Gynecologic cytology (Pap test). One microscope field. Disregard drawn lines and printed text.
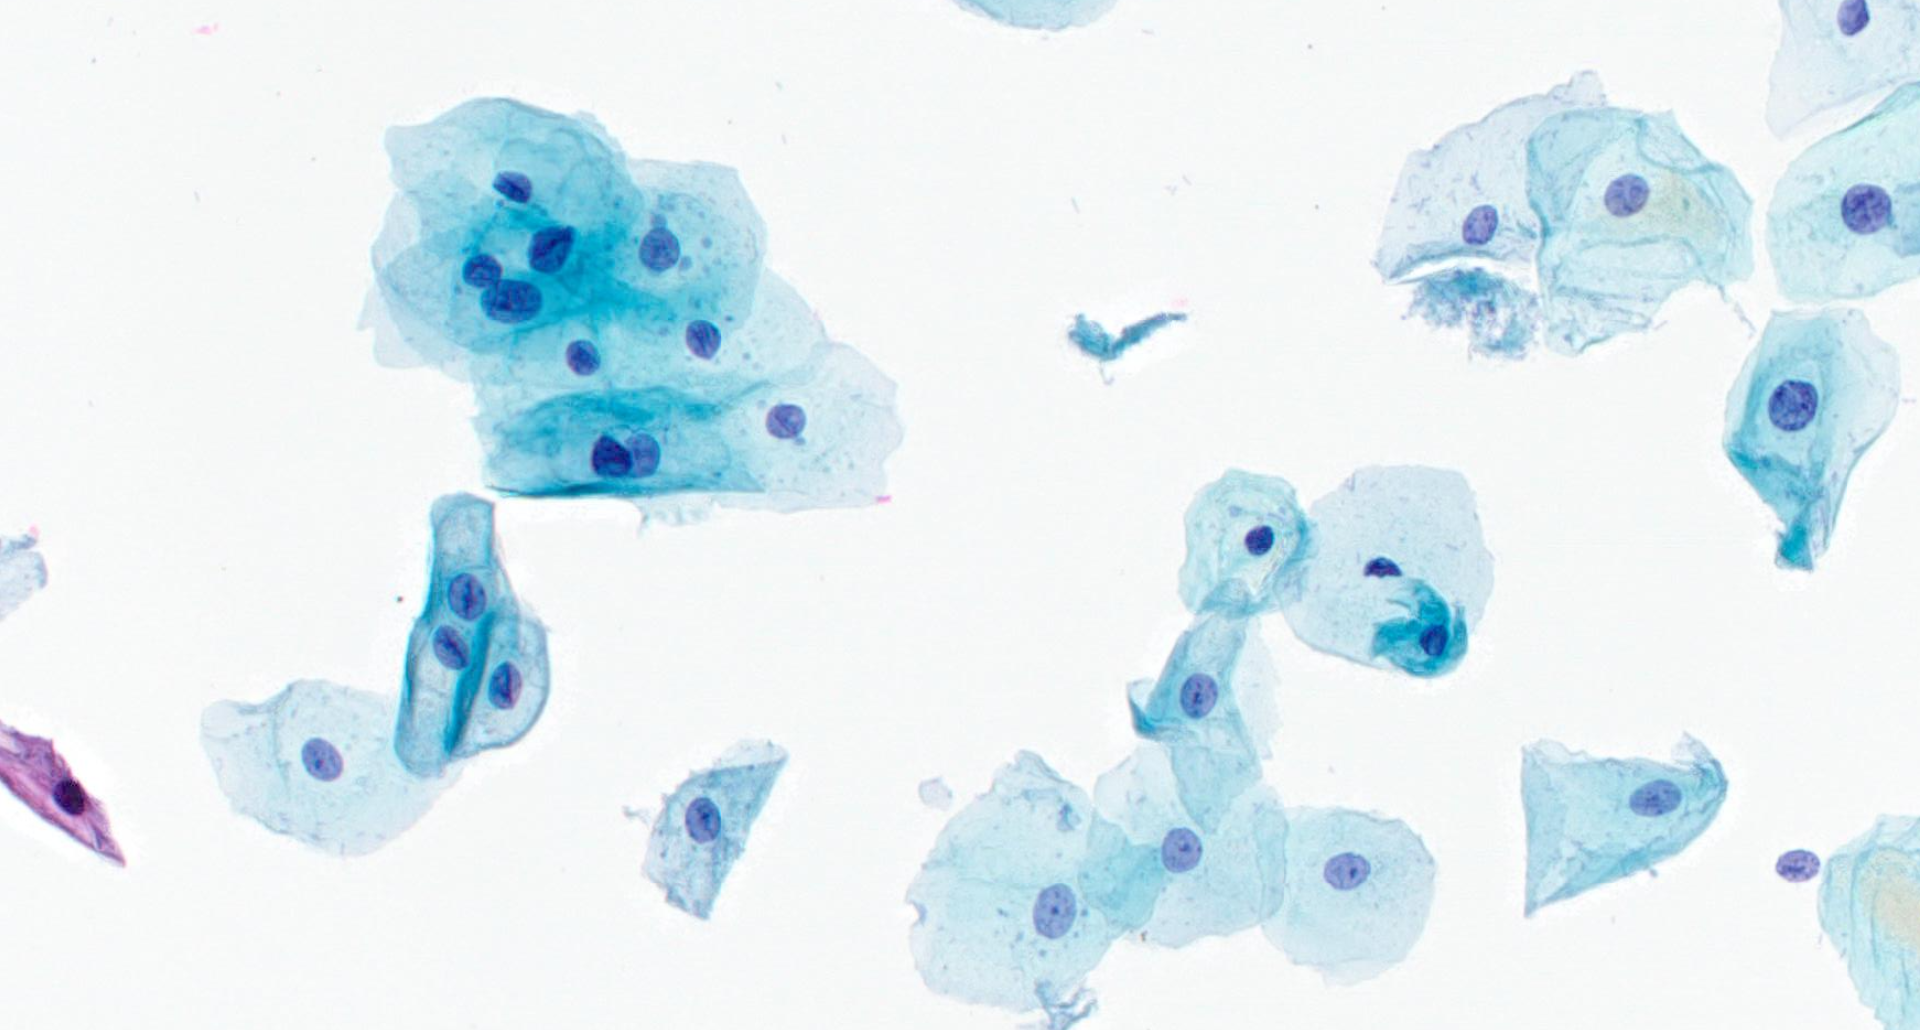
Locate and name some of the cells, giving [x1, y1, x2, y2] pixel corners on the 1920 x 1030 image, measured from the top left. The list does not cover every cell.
- [135, 496, 571, 877]: intermediate squamous cell(s)
- [327, 78, 947, 534]: intermediate squamous cell(s)
- [600, 708, 814, 954]: intermediate squamous cell(s)
- [875, 446, 1500, 1017]: intermediate squamous cell(s)
- [1351, 40, 1764, 376]: intermediate squamous cell(s)
- [1511, 719, 1728, 915]: intermediate squamous cell(s)